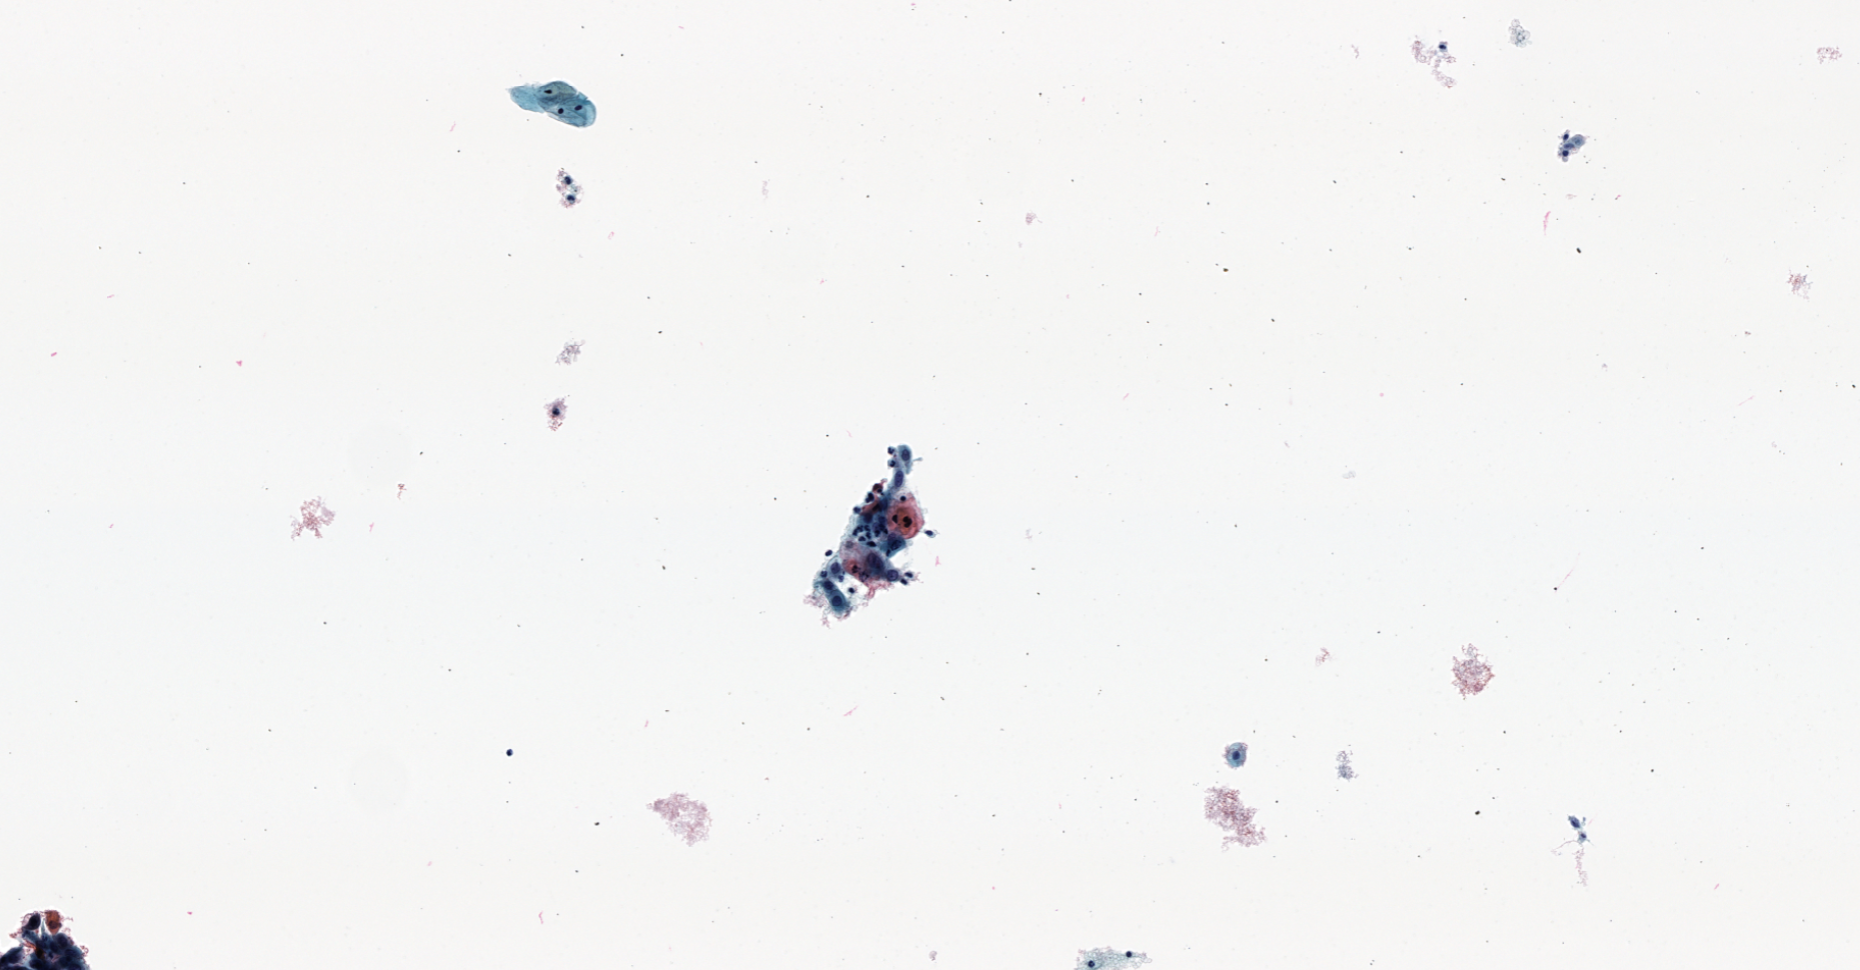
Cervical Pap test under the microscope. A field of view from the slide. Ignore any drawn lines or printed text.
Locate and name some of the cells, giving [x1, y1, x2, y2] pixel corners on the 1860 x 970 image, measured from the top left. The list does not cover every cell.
HSIL at [12, 901, 62, 944]
Superficial squamous cell(s) at [472, 59, 641, 180]
Squamous metaplasia at [1221, 728, 1255, 777]